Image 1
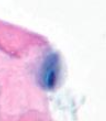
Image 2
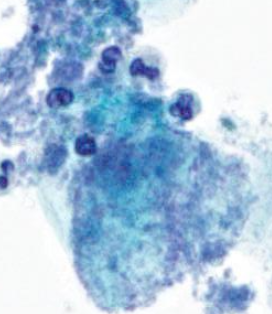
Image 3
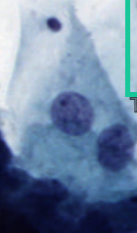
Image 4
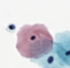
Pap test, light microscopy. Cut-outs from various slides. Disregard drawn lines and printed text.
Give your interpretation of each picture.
Image 1: Trichomonas vaginalis
Image 2: Gardnerella vaginalis (shift in flora suggestive of bacterial vaginosis)
Image 3: intermediate squamous cell(s)
Image 4: superficial squamous cell(s)